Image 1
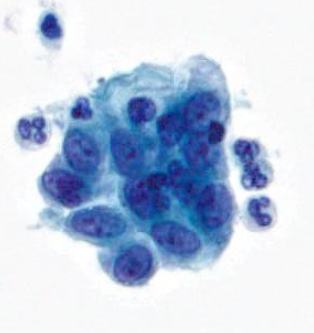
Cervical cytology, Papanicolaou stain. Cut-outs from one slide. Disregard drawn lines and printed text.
The finding here is squamous metaplasia.
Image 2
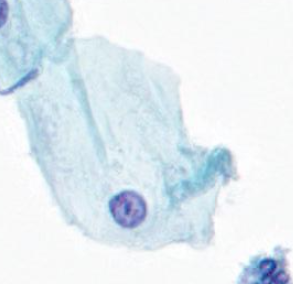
Seen here: intermediate squamous cell(s) (category: normal cellular component).
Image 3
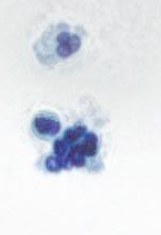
This shows neutrophil(s).
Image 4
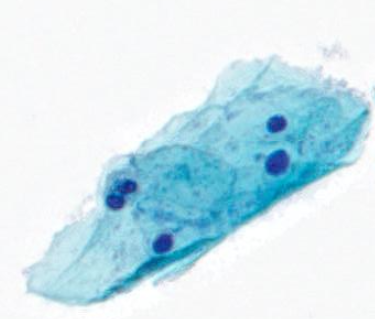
Superficial squamous cell(s). Category: normal cellular component.
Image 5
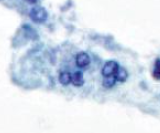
Read as neutrophil(s).